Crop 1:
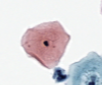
Pap test, light microscopy.
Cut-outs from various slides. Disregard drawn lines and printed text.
Finding: superficial squamous cell(s)
Category: normal cellular component
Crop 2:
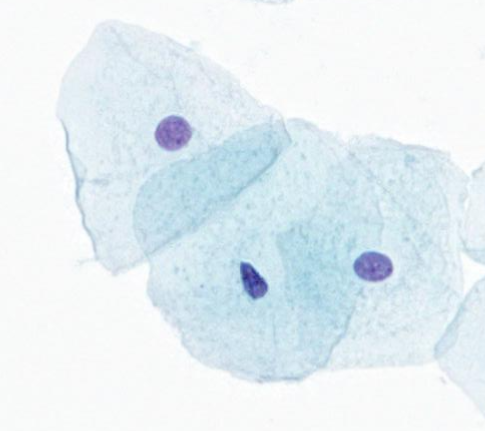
Finding: intermediate squamous cell(s)
Category: normal cellular component
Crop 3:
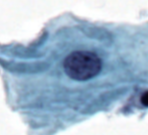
Finding: intermediate squamous cell(s)
Category: normal cellular component
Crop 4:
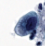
Finding: LSIL
Category: epithelial cell abnormality, squamous
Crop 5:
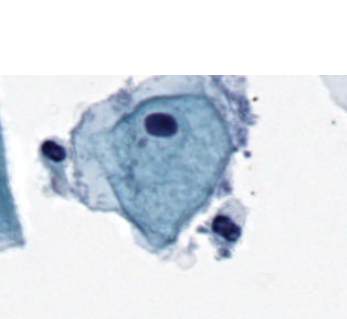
Finding: intermediate squamous cell(s)
Category: normal cellular component